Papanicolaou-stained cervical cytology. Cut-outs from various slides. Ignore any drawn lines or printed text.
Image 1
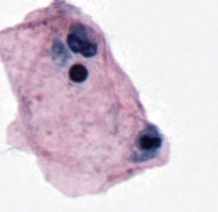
Superficial squamous cell(s). Category: normal cellular component.
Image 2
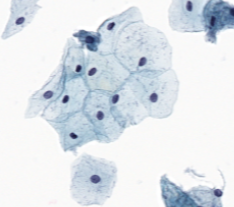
Seen here: intermediate squamous cell(s) (category: normal cellular component).
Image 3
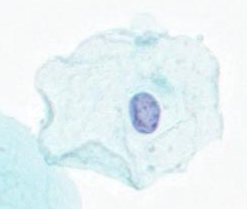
Intermediate squamous cell(s).
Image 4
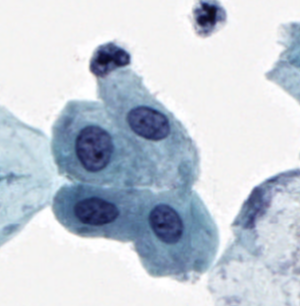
The finding here is squamous metaplasia.
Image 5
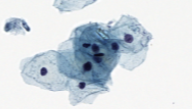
Read as intermediate squamous cell(s).